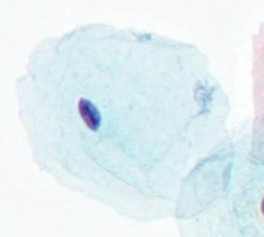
Papanicolaou-stained cervical cytology.
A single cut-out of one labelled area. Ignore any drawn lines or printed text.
{"finding": "intermediate squamous cell(s)", "category": "normal cellular component"}